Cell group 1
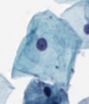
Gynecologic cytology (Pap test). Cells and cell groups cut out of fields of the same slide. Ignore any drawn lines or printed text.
{"finding": "intermediate squamous cell(s)", "category": "normal cellular component"}
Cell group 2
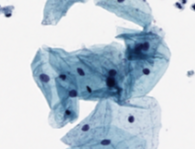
{"finding": "intermediate squamous cell(s)", "category": "normal cellular component"}
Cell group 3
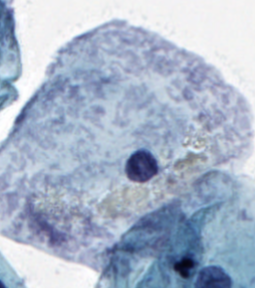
{"finding": "Gardnerella vaginalis", "category": "organism"}